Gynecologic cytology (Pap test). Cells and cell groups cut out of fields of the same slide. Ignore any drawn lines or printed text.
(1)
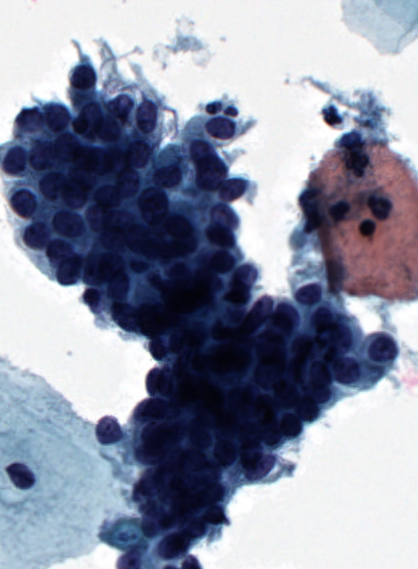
Finding: endocervical glandular cell(s)
Category: normal cellular component
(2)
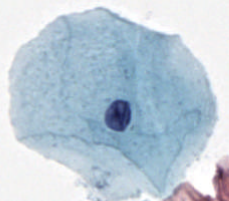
Finding: intermediate squamous cell(s)
Category: normal cellular component
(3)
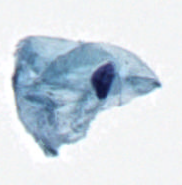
Finding: intermediate squamous cell(s)
Category: normal cellular component
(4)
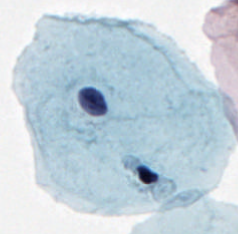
Finding: intermediate squamous cell(s)
Category: normal cellular component
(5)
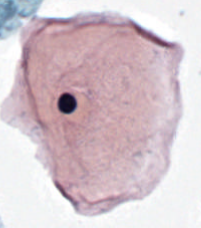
Finding: superficial squamous cell(s)
Category: normal cellular component
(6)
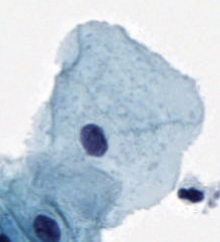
Finding: intermediate squamous cell(s)
Category: normal cellular component